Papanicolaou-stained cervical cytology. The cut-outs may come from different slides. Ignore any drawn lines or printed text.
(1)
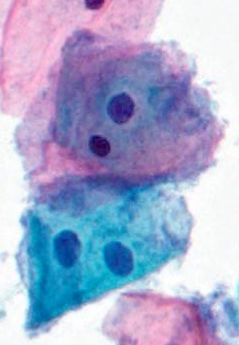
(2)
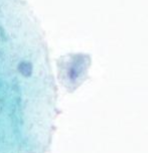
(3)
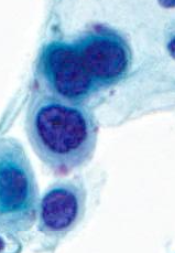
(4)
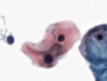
Image 1: Gardnerella vaginalis (shift in flora suggestive of bacterial vaginosis)
Image 2: Trichomonas vaginalis
Image 3: HSIL
Image 4: keratotic change